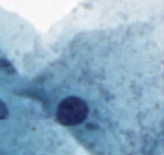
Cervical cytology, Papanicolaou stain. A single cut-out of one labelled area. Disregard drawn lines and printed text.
{"finding": "intermediate squamous cell(s)", "category": "normal cellular component"}